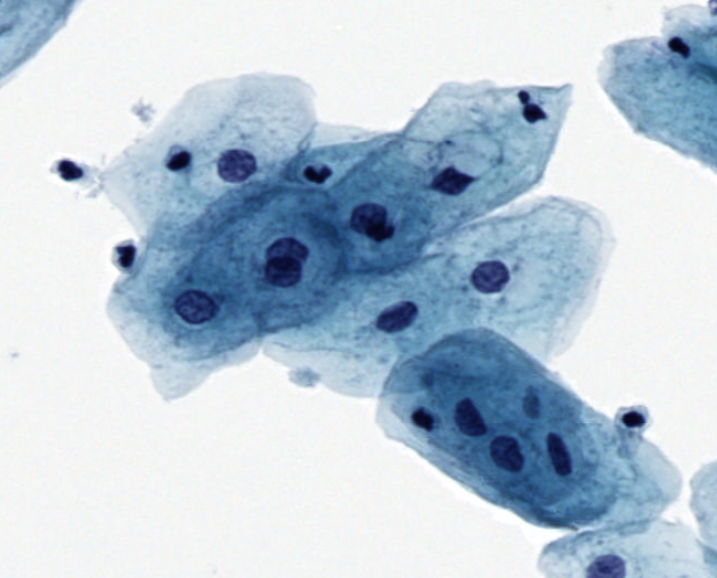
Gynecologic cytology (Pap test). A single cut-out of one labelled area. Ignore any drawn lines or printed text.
Intermediate squamous cell(s). Category: normal cellular component.